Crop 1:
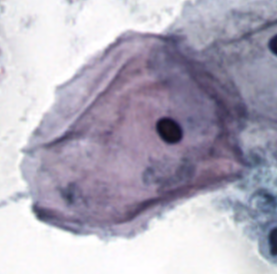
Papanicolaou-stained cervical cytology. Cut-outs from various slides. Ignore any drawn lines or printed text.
This shows superficial squamous cell(s).
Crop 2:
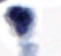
Interpretation: polymorphonuclear neutrophil(s).
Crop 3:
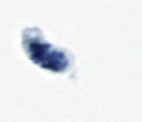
Polymorphonuclear neutrophil(s).